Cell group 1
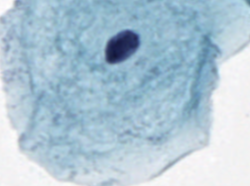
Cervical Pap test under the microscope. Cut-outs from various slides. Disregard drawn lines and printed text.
{"finding": "intermediate squamous cell(s)", "category": "normal cellular component"}
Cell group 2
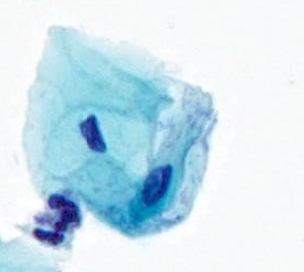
{"finding": "superficial squamous cell(s)", "category": "normal cellular component"}